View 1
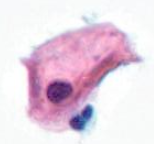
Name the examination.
Gynecologic cytology (Pap test).
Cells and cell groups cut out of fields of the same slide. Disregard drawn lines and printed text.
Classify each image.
This shows superficial squamous cell(s).
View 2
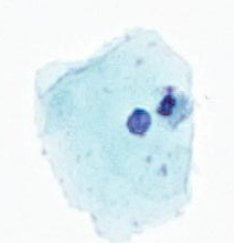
Superficial squamous cell(s). Category: normal cellular component.